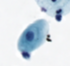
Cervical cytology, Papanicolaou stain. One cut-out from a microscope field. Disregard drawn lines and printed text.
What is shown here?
The finding here is squamous metaplasia.